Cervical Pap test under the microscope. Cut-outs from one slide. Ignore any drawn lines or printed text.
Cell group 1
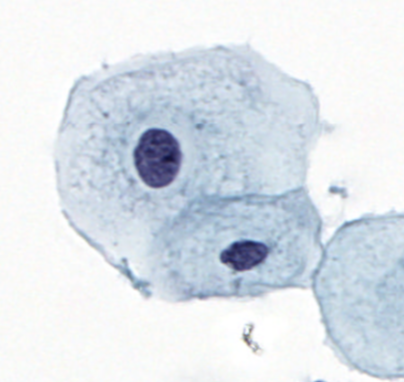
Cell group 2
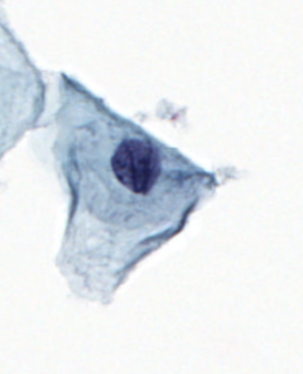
Cell group 1: squamous cell(s) with repair
Cell group 2: atypical squamous cells of undetermined significance (ASC-US)